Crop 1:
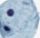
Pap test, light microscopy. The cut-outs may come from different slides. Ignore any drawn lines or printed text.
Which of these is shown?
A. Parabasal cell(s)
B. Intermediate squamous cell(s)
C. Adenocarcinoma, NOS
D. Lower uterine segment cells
B. Intermediate squamous cell(s)
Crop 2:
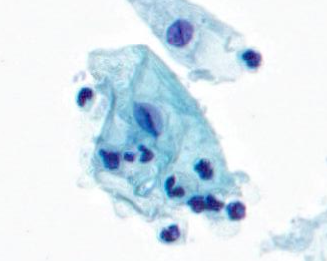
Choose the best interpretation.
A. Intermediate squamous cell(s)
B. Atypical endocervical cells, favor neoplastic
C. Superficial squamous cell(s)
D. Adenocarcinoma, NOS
A. Intermediate squamous cell(s)